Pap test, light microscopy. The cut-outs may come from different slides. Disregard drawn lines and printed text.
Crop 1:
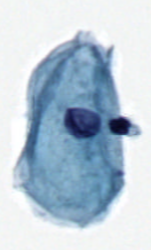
Intermediate squamous cell(s).
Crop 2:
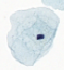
This shows superficial squamous cell(s).
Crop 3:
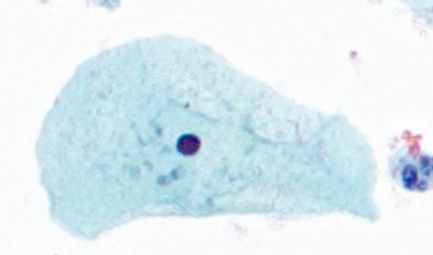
The finding here is superficial squamous cell(s).
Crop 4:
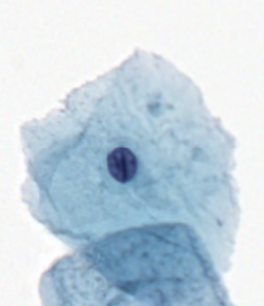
Read as intermediate squamous cell(s).
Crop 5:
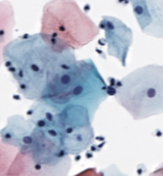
Intermediate squamous cell(s).
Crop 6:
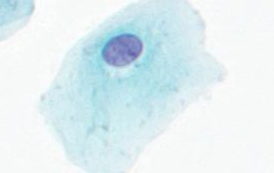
The finding here is intermediate squamous cell(s).